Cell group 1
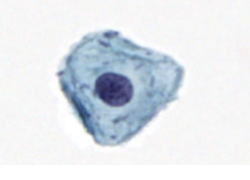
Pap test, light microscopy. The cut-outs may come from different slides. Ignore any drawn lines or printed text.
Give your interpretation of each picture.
Seen here: parabasal cell(s) (category: normal cellular component).
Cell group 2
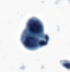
The finding here is HSIL.